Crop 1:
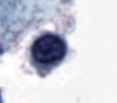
Gynecologic cytology (Pap test).
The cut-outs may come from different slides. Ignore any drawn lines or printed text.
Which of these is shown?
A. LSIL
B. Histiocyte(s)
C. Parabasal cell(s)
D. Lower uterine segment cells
B. Histiocyte(s)
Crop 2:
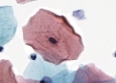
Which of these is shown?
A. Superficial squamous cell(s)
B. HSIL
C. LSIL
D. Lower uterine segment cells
A. Superficial squamous cell(s)
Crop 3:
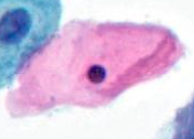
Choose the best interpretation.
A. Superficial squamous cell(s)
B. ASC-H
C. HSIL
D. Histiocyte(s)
A. Superficial squamous cell(s)